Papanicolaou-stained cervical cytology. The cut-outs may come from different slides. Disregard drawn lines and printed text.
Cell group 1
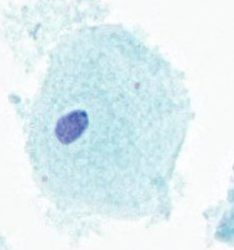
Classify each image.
Interpretation: intermediate squamous cell(s).
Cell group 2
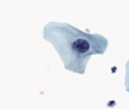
Seen here: low-grade squamous intraepithelial lesion (LSIL) (category: epithelial cell abnormality, squamous).
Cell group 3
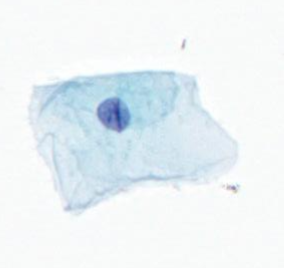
The finding here is intermediate squamous cell(s).
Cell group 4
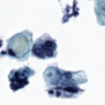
Low-grade squamous intraepithelial lesion (LSIL).
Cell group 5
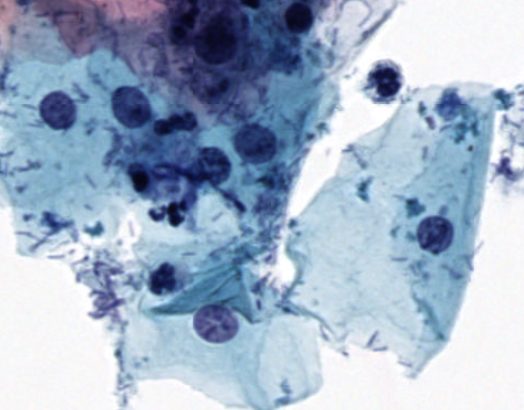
Interpretation: intermediate squamous cell(s).
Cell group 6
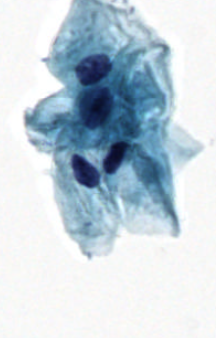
Intermediate squamous cell(s).